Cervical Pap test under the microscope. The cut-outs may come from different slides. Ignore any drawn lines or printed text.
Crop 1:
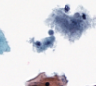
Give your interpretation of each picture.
This shows Trichomonas vaginalis.
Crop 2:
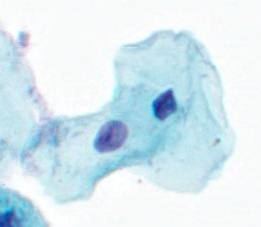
The finding here is intermediate squamous cell(s).
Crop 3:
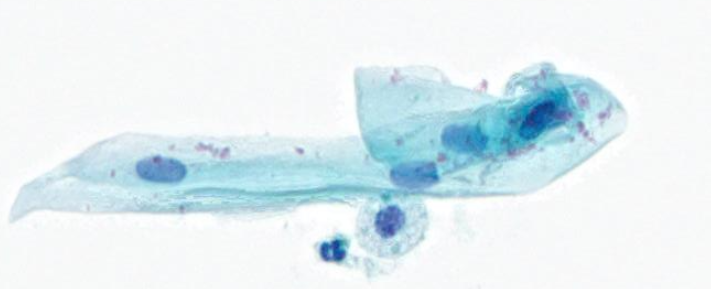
Interpretation: squamous metaplasia.
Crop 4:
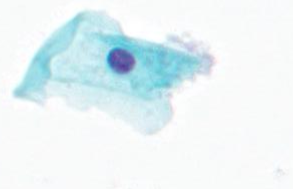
Interpretation: intermediate squamous cell(s).
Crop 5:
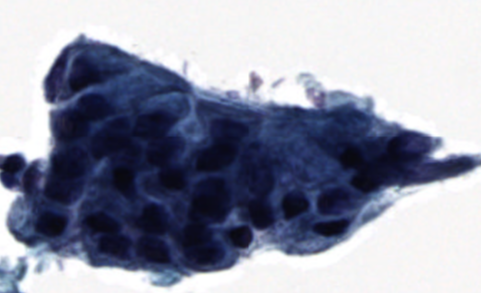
Endocervical glandular cell(s).